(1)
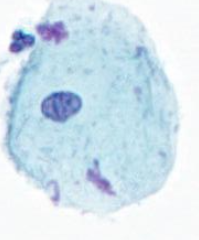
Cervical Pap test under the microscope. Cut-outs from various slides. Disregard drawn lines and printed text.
Gardnerella vaginalis (shift in flora suggestive of bacterial vaginosis). Category: organism.
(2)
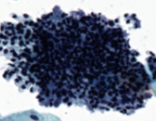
Read as neutrophil(s).
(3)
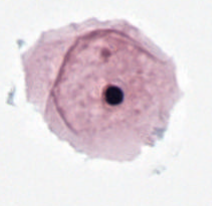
Seen here: superficial squamous cell(s) (category: normal cellular component).
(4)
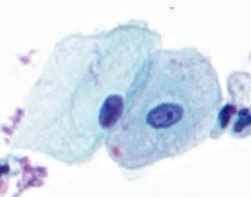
Read as intermediate squamous cell(s).
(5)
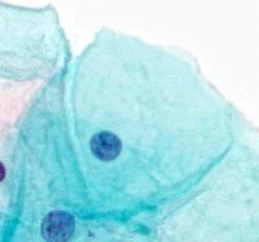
The finding here is intermediate squamous cell(s).